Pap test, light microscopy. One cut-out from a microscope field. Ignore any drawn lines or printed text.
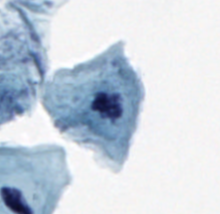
{"finding": "superficial squamous cell(s)", "category": "normal cellular component"}